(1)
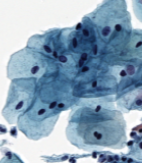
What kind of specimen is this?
Pap test, light microscopy.
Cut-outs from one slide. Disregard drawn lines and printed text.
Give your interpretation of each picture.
Read as intermediate squamous cell(s).
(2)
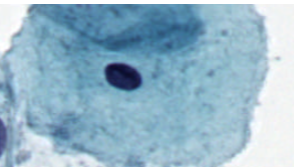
Read as intermediate squamous cell(s).
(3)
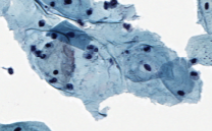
Intermediate squamous cell(s).
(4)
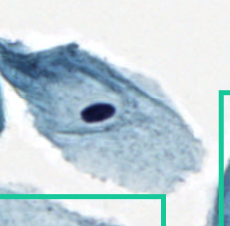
Intermediate squamous cell(s). Category: normal cellular component.
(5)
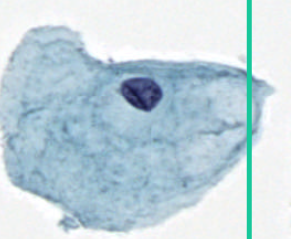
Intermediate squamous cell(s). Category: normal cellular component.